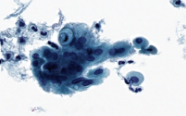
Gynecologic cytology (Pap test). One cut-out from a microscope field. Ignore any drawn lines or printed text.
This shows parabasal cell(s).